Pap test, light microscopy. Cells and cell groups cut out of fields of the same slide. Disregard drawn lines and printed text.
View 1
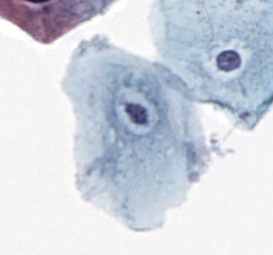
The finding here is squamous cell(s) with a perinuclear halo.
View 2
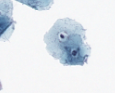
Interpretation: squamous cell(s) with a perinuclear halo.
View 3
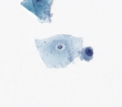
Squamous cell(s) with a perinuclear halo.